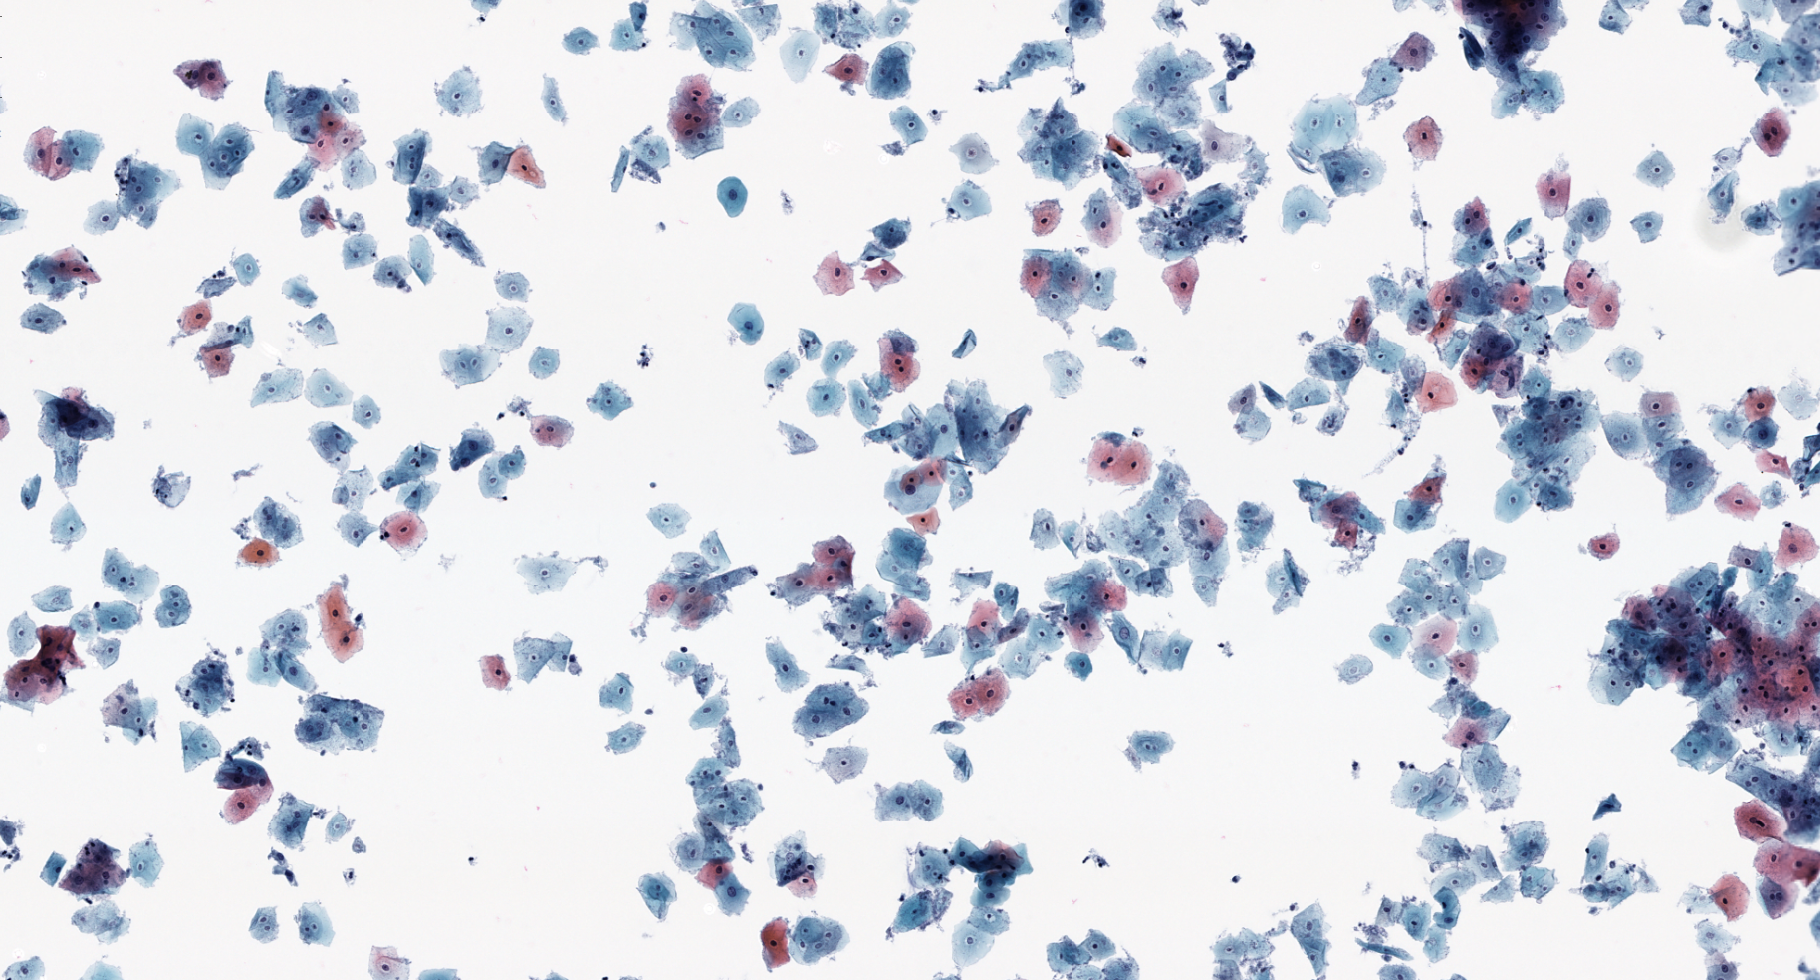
Gynecologic cytology (Pap test).
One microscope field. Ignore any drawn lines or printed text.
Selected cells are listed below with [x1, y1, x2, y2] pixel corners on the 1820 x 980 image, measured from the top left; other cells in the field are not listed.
1. Squamous cell(s) with a perinuclear halo: [120, 559, 223, 660]
2. Squamous cell(s) with a perinuclear halo: [144, 88, 295, 220]
3. Squamous cell(s) with a perinuclear halo: [450, 237, 566, 327]
4. Squamous cell(s) with a perinuclear halo: [919, 113, 1024, 195]